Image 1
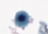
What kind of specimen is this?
Cervical cytology, Papanicolaou stain.
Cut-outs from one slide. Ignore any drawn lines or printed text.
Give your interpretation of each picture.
Seen here: basal cell(s) (category: normal cellular component).
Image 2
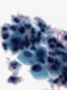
Interpretation: squamous metaplasia.
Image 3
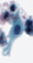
The finding here is squamous metaplasia.
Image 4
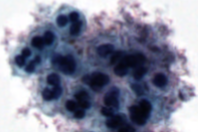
The finding here is neutrophil(s).